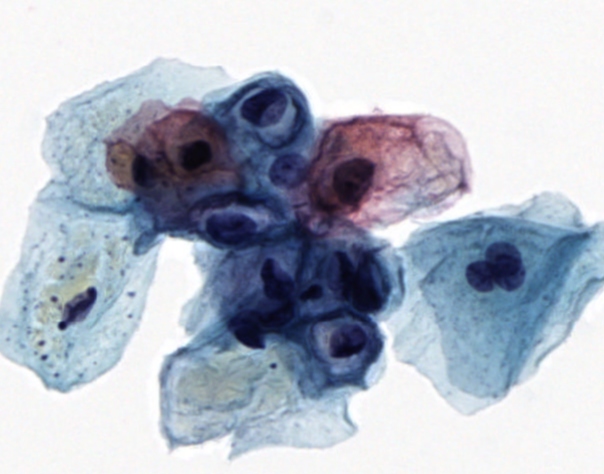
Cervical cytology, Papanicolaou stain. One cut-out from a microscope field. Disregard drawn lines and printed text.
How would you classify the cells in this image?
LSIL.